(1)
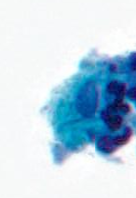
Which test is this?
Pap test, light microscopy.
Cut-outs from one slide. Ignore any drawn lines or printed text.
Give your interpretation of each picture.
Seen here: squamous metaplasia (category: non-neoplastic finding).
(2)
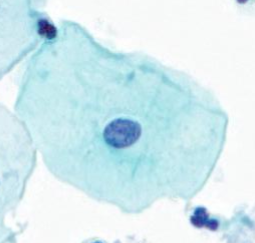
Intermediate squamous cell(s).
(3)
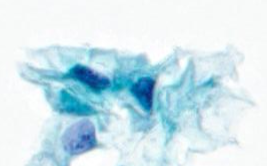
Seen here: ASC-US (category: epithelial cell abnormality, squamous).
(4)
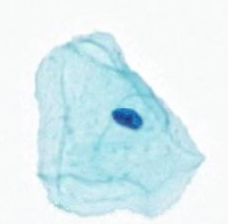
Interpretation: intermediate squamous cell(s).
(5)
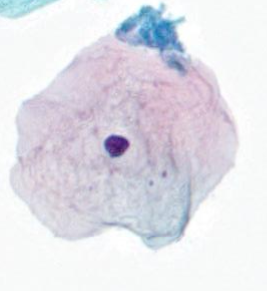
Superficial squamous cell(s).
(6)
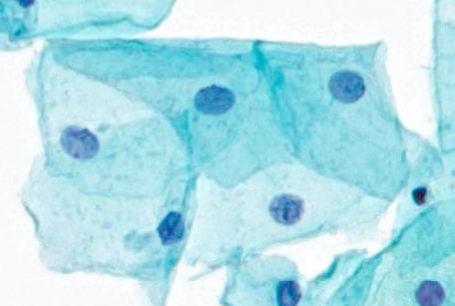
Interpretation: intermediate squamous cell(s).
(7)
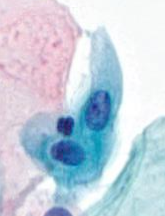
The finding here is ASC-US.
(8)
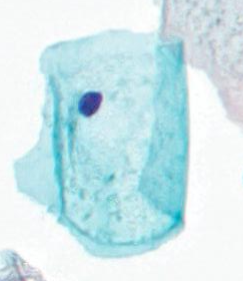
Seen here: superficial squamous cell(s) (category: normal cellular component).